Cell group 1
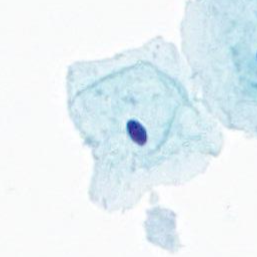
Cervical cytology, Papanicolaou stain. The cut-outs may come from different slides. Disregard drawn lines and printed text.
Seen here: superficial squamous cell(s) (category: normal cellular component).
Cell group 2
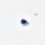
Neutrophil(s).
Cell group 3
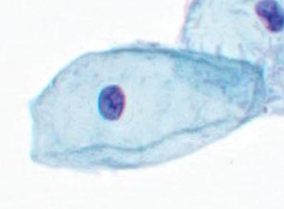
Read as intermediate squamous cell(s).
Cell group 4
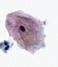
Superficial squamous cell(s). Category: normal cellular component.
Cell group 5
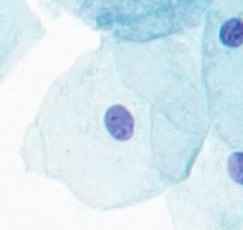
Interpretation: intermediate squamous cell(s).